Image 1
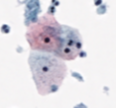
Cervical cytology, Papanicolaou stain.
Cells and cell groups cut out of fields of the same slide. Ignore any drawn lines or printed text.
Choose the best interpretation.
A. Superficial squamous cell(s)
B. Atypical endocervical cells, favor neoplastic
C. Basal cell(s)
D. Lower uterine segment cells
A. Superficial squamous cell(s)
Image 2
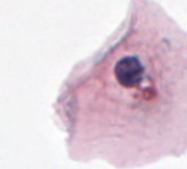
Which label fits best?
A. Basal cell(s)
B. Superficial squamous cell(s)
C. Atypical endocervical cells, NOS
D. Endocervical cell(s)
B. Superficial squamous cell(s)